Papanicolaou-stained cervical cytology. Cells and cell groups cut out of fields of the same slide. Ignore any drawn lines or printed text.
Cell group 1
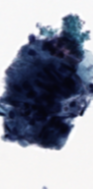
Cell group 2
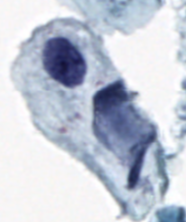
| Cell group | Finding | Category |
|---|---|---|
| 1 | endocervical cell(s) | normal cellular component |
| 2 | atypical squamous cells of undetermined significance (ASC-US) | epithelial cell abnormality, squamous |